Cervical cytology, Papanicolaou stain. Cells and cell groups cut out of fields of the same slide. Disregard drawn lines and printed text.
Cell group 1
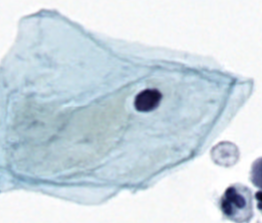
{"finding": "superficial squamous cell(s)", "category": "normal cellular component"}
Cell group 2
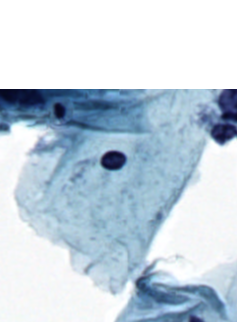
{"finding": "intermediate squamous cell(s)", "category": "normal cellular component"}